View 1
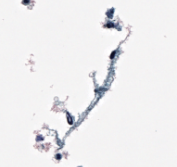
Cervical Pap test under the microscope.
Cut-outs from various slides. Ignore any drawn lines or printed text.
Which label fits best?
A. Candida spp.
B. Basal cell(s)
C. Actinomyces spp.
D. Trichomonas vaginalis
A. Candida spp.
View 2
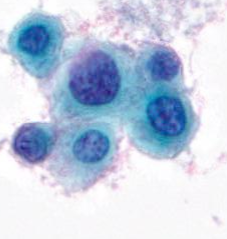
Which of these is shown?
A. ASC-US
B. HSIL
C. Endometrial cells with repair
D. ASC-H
B. HSIL
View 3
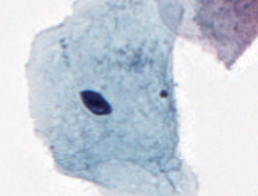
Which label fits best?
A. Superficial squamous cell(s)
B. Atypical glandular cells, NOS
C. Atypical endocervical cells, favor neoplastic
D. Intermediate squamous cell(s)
A. Superficial squamous cell(s)